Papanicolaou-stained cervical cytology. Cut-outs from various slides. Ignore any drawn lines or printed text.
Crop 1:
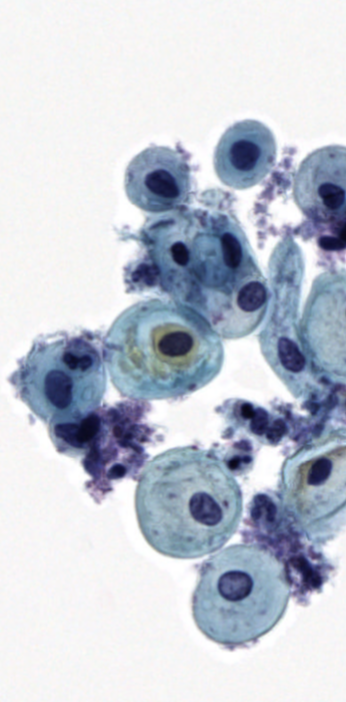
Parabasal cell(s). Category: normal cellular component.
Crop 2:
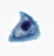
Read as LSIL.
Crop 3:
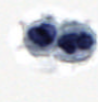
Read as neutrophil(s).